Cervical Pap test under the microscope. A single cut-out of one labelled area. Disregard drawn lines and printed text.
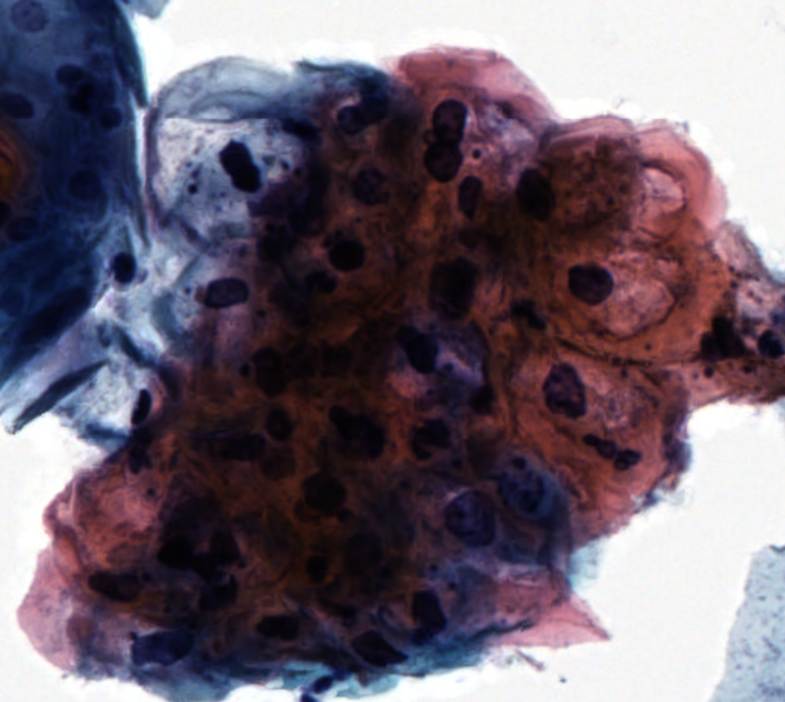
Low-grade squamous intraepithelial lesion (LSIL). Category: epithelial cell abnormality, squamous.